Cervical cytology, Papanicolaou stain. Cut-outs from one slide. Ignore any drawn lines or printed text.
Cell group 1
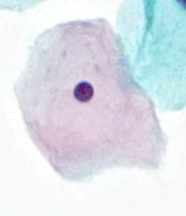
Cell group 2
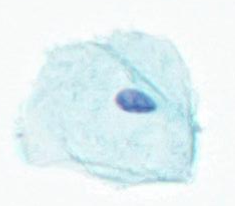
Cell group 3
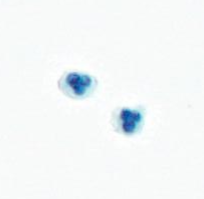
{"cell_group_1": "superficial squamous cell(s)", "cell_group_2": "intermediate squamous cell(s)", "cell_group_3": "neutrophil(s)"}